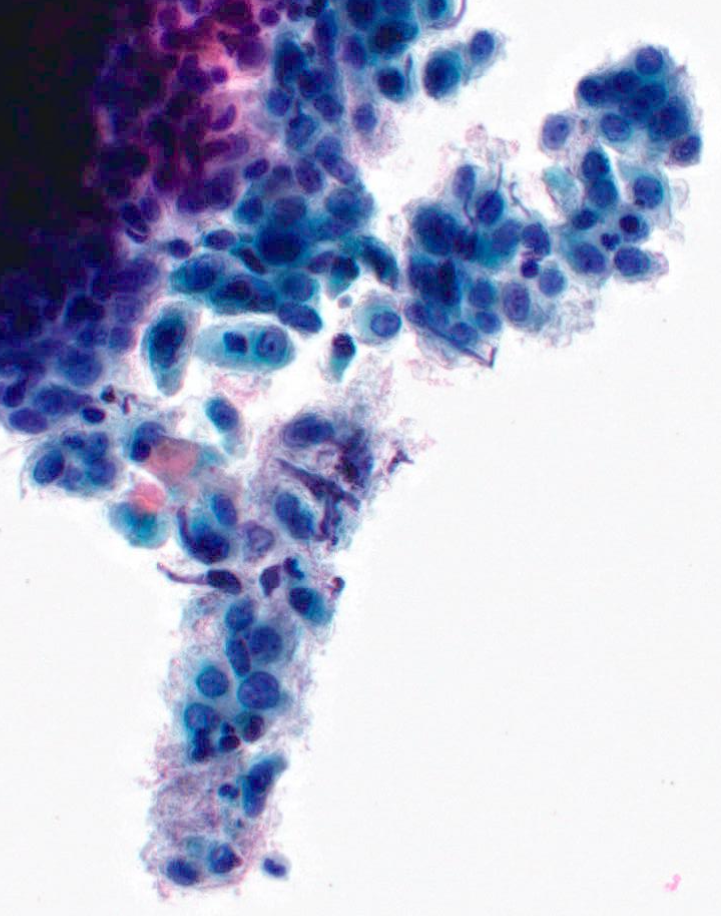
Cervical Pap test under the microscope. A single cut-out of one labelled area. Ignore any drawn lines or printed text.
The finding here is squamous cell carcinoma.